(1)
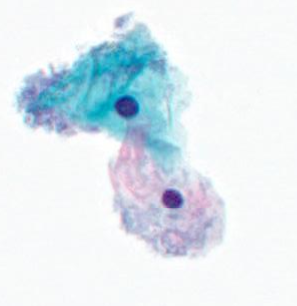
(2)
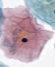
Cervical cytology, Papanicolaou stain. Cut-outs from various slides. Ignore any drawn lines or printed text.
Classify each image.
Image 1: superficial squamous cell(s)
Image 2: superficial squamous cell(s)